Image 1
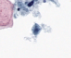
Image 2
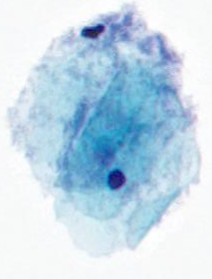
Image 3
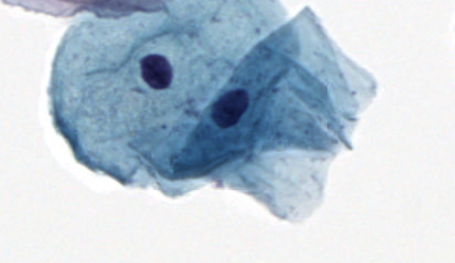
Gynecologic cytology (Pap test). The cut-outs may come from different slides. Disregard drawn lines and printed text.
Image 1: Trichomonas vaginalis
Image 2: Gardnerella vaginalis
Image 3: intermediate squamous cell(s)